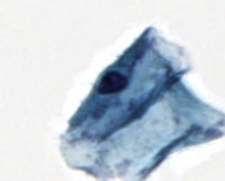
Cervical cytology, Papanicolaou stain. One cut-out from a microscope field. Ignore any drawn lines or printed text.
Finding: superficial squamous cell(s)
Category: normal cellular component